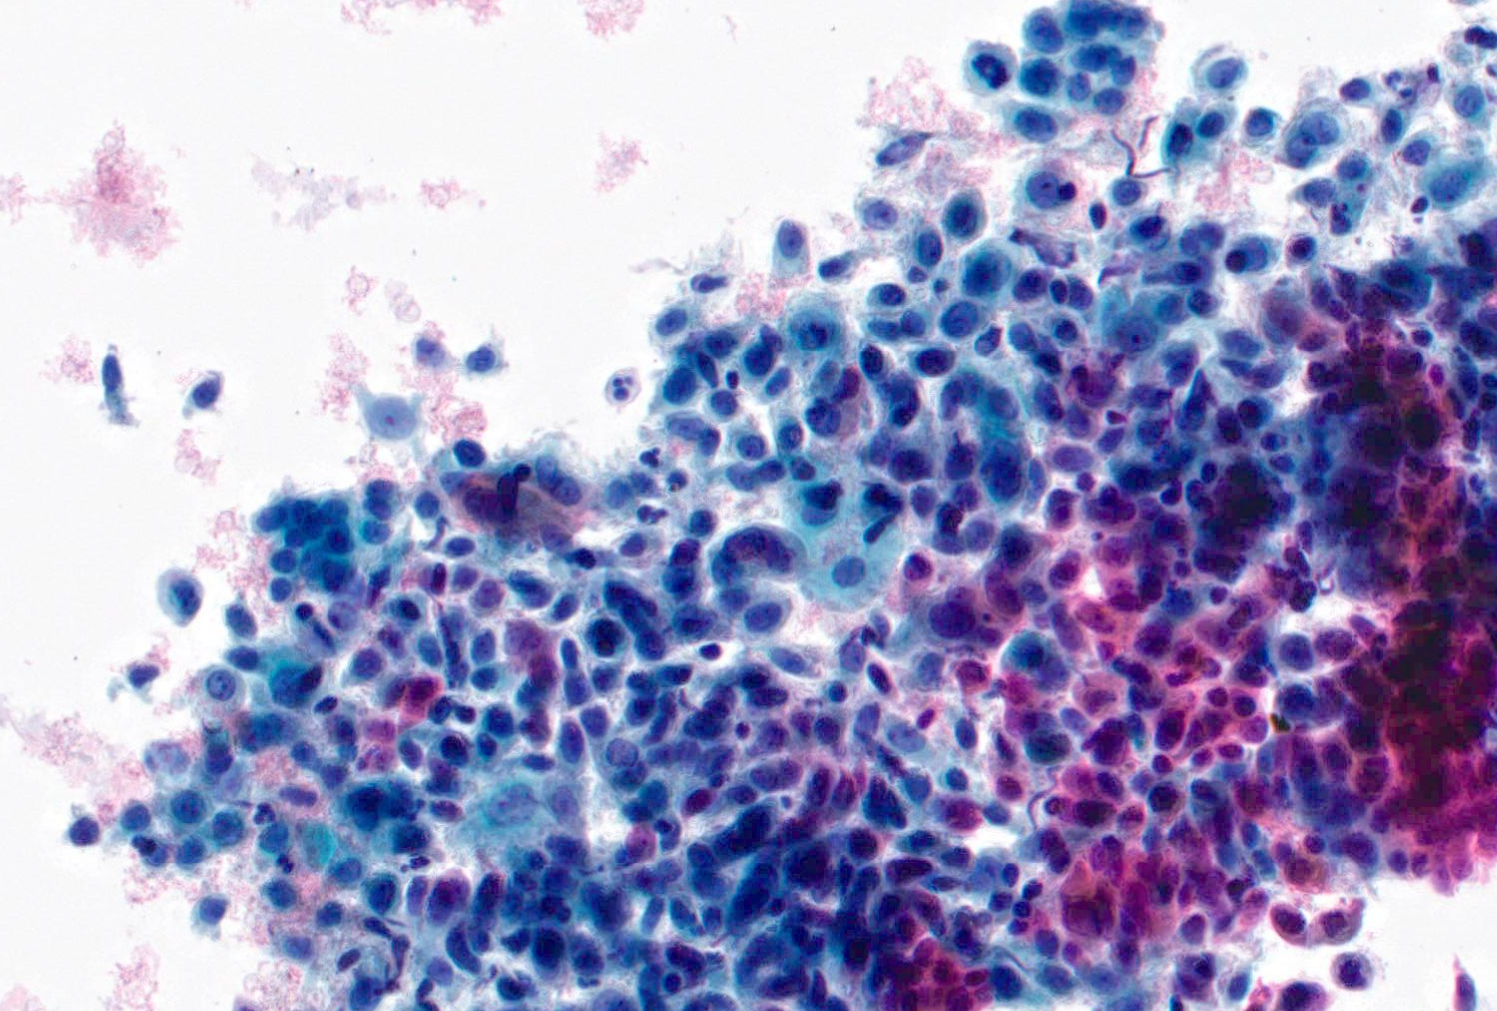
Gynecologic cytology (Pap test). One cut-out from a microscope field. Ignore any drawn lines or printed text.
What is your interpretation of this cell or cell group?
Interpretation: squamous cell carcinoma.